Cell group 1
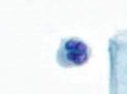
Cervical cytology, Papanicolaou stain.
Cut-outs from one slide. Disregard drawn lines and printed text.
{"finding": "neutrophil(s)"}
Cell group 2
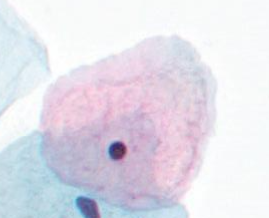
{"finding": "superficial squamous cell(s)", "category": "normal cellular component"}
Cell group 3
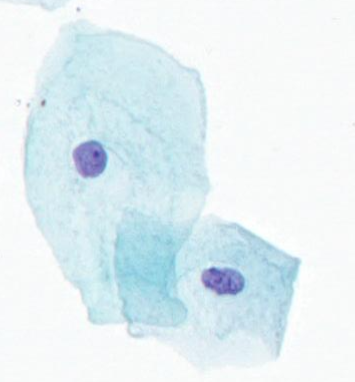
{"finding": "intermediate squamous cell(s)", "category": "normal cellular component"}
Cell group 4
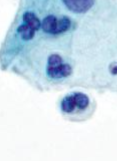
{"finding": "neutrophil(s)"}
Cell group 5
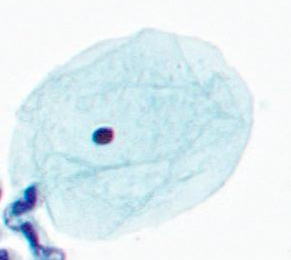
{"finding": "superficial squamous cell(s)", "category": "normal cellular component"}
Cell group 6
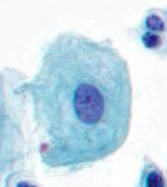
{"finding": "intermediate squamous cell(s)", "category": "normal cellular component"}
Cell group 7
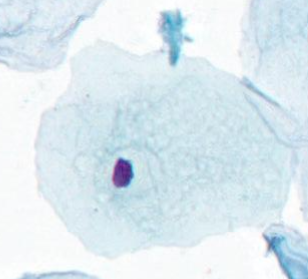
{"finding": "superficial squamous cell(s)", "category": "normal cellular component"}
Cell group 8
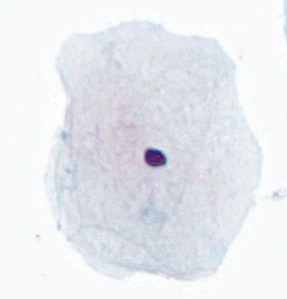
{"finding": "superficial squamous cell(s)", "category": "normal cellular component"}